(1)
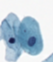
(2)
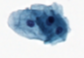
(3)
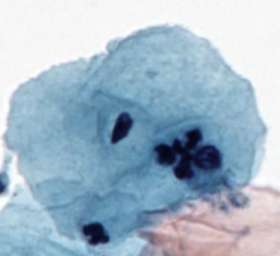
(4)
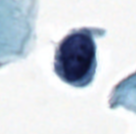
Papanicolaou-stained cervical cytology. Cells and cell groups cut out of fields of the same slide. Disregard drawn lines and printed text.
Image 1: squamous metaplasia
Image 2: squamous metaplasia
Image 3: superficial squamous cell(s)
Image 4: atypical glandular cells, favor neoplastic (AGC-FN)